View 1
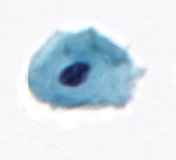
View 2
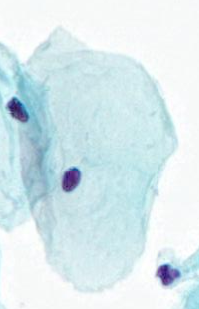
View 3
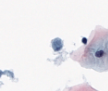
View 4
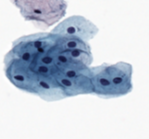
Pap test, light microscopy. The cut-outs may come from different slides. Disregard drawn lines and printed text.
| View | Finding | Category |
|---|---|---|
| 1 | squamous metaplasia | non-neoplastic finding |
| 2 | superficial squamous cell(s) | normal cellular component |
| 3 | Trichomonas vaginalis | organism |
| 4 | intermediate squamous cell(s) | normal cellular component |